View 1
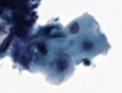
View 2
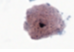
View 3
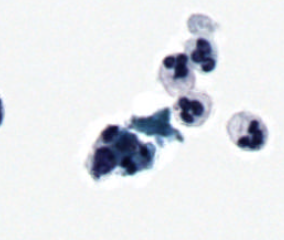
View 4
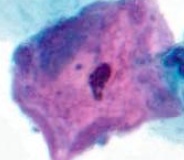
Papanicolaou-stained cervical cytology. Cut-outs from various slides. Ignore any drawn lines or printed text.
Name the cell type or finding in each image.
View 1: squamous metaplasia
View 2: superficial squamous cell(s)
View 3: neutrophil(s)
View 4: superficial squamous cell(s)